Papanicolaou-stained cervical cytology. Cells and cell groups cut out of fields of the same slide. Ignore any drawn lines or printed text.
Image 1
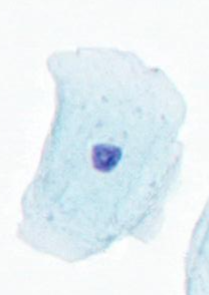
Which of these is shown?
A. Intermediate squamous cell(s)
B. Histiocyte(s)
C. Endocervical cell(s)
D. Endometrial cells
A. Intermediate squamous cell(s)
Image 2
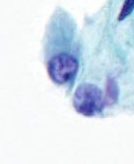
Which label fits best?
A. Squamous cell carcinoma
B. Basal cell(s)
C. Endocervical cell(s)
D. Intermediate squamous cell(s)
C. Endocervical cell(s)